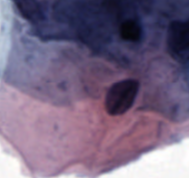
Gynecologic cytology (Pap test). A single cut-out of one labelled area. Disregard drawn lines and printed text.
Superficial squamous cell(s). Category: normal cellular component.